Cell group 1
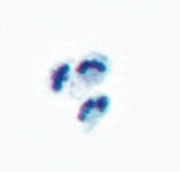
Cervical cytology, Papanicolaou stain.
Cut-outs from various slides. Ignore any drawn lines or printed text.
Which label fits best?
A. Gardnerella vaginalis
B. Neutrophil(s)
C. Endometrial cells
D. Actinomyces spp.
B. Neutrophil(s)
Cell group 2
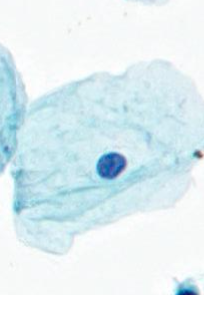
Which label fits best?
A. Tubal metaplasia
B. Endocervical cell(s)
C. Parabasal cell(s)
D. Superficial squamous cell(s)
D. Superficial squamous cell(s)